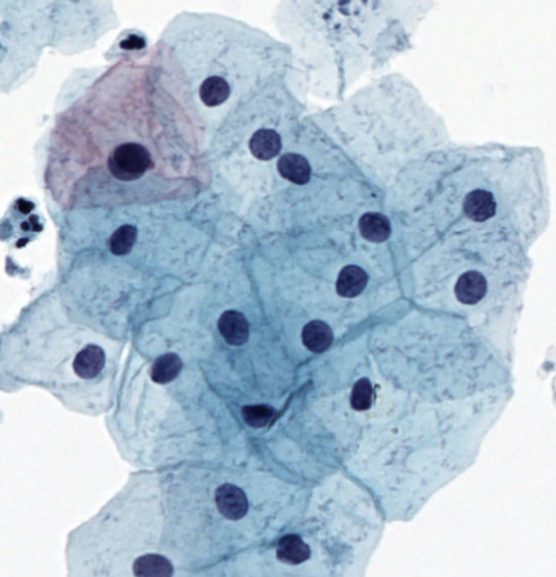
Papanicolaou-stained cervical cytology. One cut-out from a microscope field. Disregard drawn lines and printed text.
Interpretation: intermediate squamous cell(s).